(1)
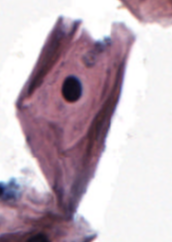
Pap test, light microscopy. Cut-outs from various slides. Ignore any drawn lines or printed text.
Seen here: superficial squamous cell(s) (category: normal cellular component).
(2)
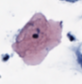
Interpretation: superficial squamous cell(s).